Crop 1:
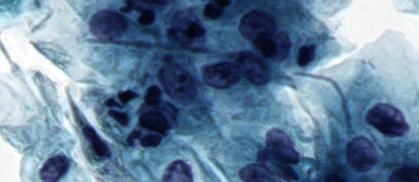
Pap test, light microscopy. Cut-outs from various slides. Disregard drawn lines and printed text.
{"finding": "Candida spp.", "category": "organism"}
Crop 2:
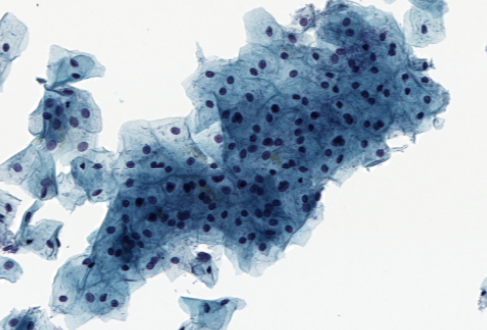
{"finding": "intermediate squamous cell(s)", "category": "normal cellular component"}
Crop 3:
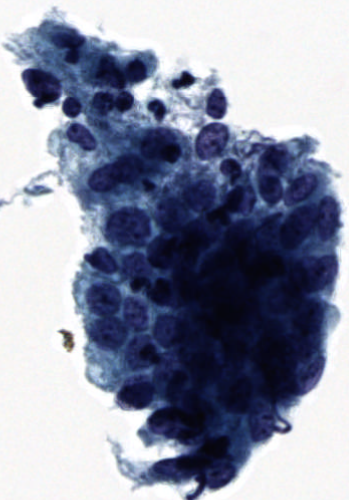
{"finding": "HSIL", "category": "epithelial cell abnormality, squamous"}
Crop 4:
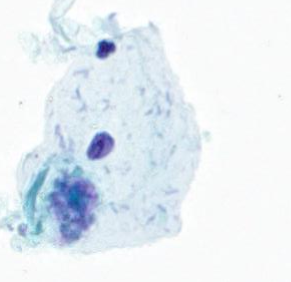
{"finding": "intermediate squamous cell(s)", "category": "normal cellular component"}